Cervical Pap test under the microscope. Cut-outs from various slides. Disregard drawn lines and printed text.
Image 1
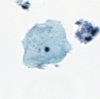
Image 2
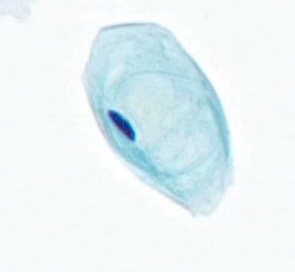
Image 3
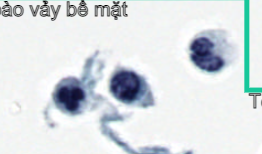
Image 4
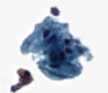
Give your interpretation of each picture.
Image 1: superficial squamous cell(s)
Image 2: intermediate squamous cell(s)
Image 3: polymorphonuclear neutrophil(s)
Image 4: Gardnerella vaginalis